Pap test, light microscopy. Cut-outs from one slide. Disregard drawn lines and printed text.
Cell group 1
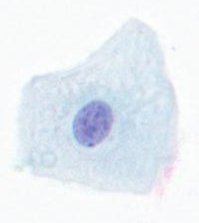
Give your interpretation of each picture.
Interpretation: intermediate squamous cell(s).
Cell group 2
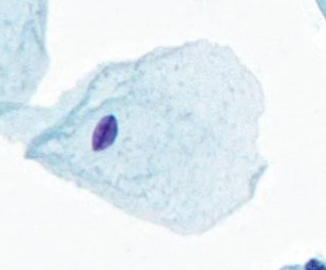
Intermediate squamous cell(s).
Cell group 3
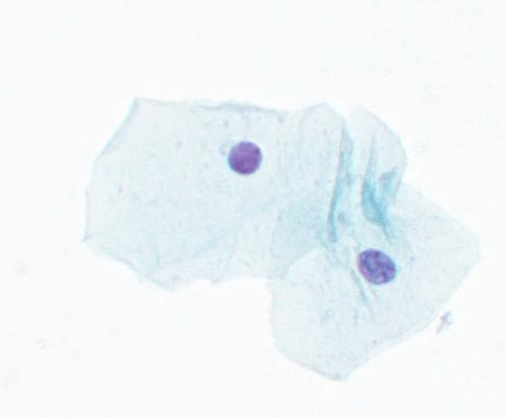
The finding here is intermediate squamous cell(s).
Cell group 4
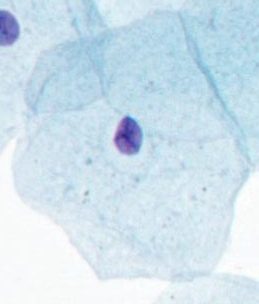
Intermediate squamous cell(s). Category: normal cellular component.
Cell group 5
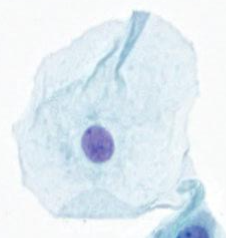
This shows intermediate squamous cell(s).
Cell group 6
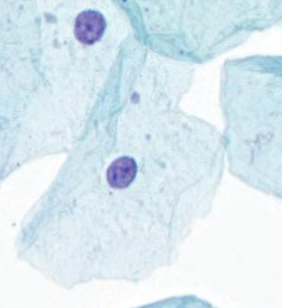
This shows intermediate squamous cell(s).
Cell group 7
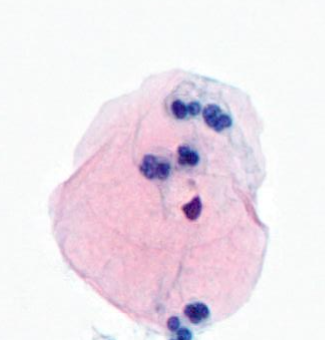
Seen here: superficial squamous cell(s) (category: normal cellular component).
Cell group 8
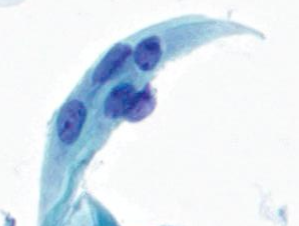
Read as squamous metaplasia.